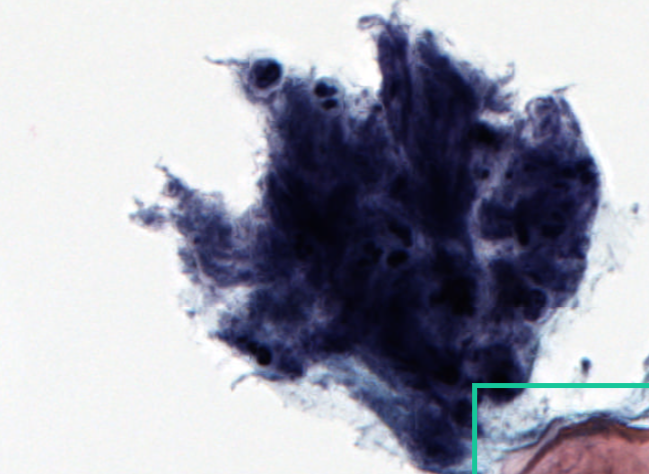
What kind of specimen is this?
Cervical cytology, Papanicolaou stain.
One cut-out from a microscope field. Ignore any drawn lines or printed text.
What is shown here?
Actinomyces spp. Category: organism.